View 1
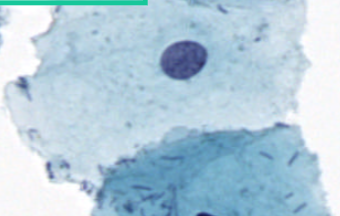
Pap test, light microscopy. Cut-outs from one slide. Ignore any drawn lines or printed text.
Finding: intermediate squamous cell(s)
Category: normal cellular component
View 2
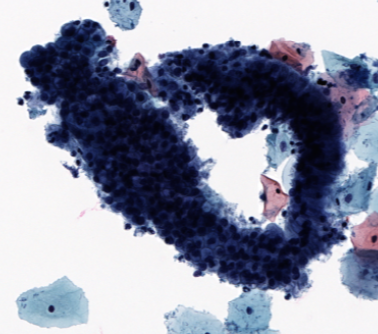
Finding: endocervical cell(s)
Category: normal cellular component
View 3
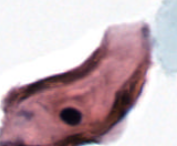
Finding: superficial squamous cell(s)
Category: normal cellular component
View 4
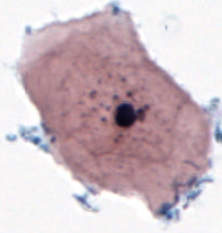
Finding: superficial squamous cell(s)
Category: normal cellular component
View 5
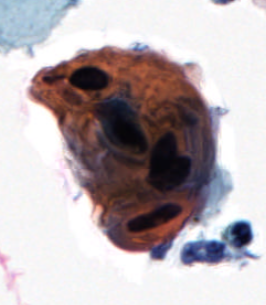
Finding: LSIL
Category: epithelial cell abnormality, squamous